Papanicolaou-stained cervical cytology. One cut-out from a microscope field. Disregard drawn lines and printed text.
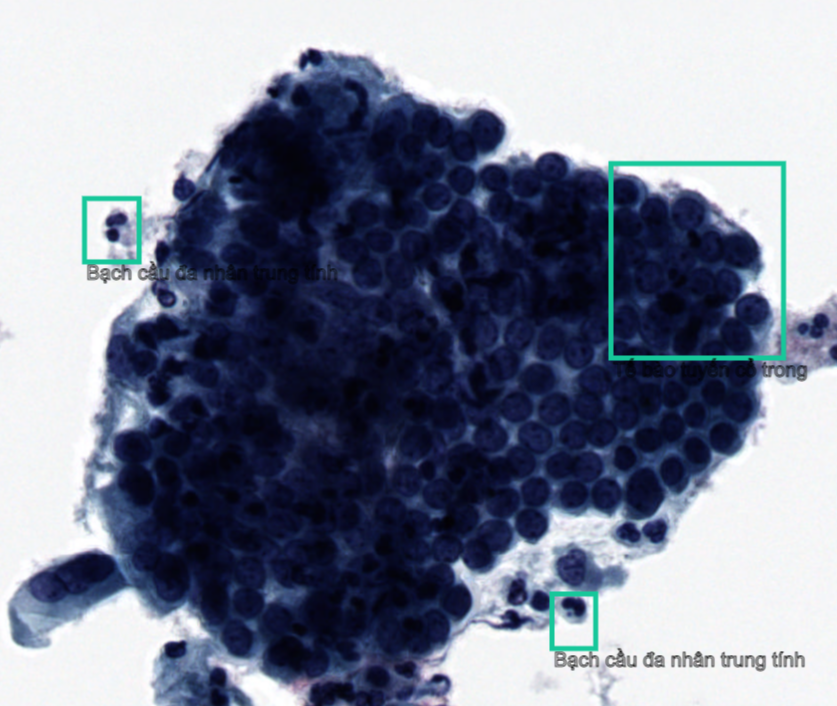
Read as endocervical cell(s).